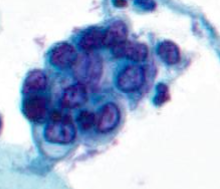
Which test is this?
Gynecologic cytology (Pap test).
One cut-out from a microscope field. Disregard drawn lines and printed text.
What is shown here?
Seen here: high-grade squamous intraepithelial lesion (HSIL) (category: epithelial cell abnormality, squamous).